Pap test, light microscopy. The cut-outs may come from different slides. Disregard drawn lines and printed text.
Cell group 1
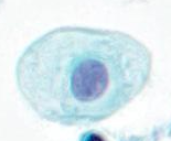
Finding: squamous metaplasia
Category: non-neoplastic finding
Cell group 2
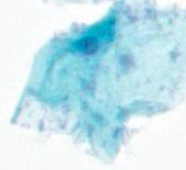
Finding: Gardnerella vaginalis (shift in flora suggestive of bacterial vaginosis)
Category: organism
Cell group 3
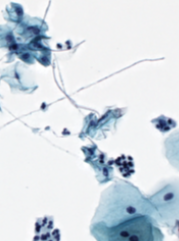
Finding: fungal organisms morphologically consistent with Candida spp.
Category: organism
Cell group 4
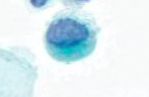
Finding: squamous metaplasia
Category: non-neoplastic finding
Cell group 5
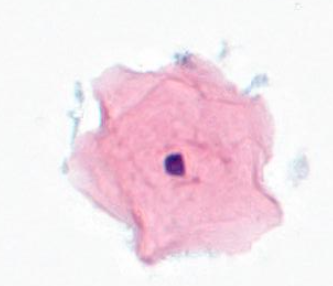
Finding: superficial squamous cell(s)
Category: normal cellular component